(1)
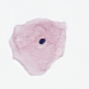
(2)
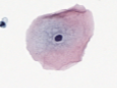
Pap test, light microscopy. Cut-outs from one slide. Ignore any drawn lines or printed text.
Image 1: superficial squamous cell(s)
Image 2: superficial squamous cell(s)